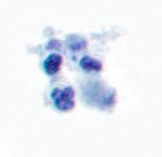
Cervical Pap test under the microscope.
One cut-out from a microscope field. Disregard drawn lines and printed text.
Finding: neutrophil(s)